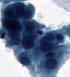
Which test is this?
Papanicolaou-stained cervical cytology.
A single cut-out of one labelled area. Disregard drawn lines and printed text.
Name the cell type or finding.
Seen here: ASC-US (category: epithelial cell abnormality, squamous).